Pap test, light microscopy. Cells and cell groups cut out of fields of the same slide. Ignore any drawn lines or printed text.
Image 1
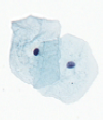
Seen here: superficial squamous cell(s) (category: normal cellular component).
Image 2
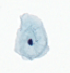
The finding here is intermediate squamous cell(s).
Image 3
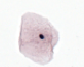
Seen here: superficial squamous cell(s) (category: normal cellular component).